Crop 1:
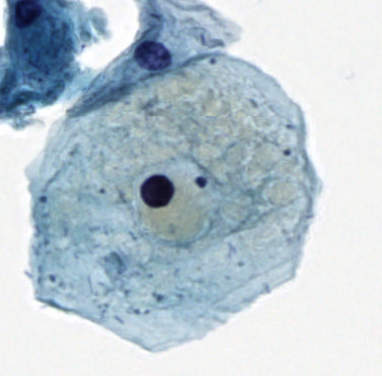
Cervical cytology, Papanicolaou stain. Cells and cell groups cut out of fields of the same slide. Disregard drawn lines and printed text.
Finding: superficial squamous cell(s)
Category: normal cellular component
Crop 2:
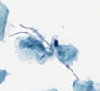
Finding: fungal organisms morphologically consistent with Candida spp.
Category: organism
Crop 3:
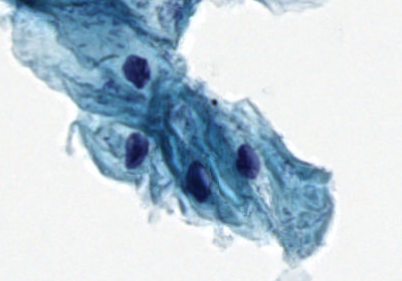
Finding: intermediate squamous cell(s)
Category: normal cellular component
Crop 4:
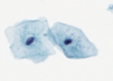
Finding: intermediate squamous cell(s)
Category: normal cellular component